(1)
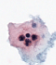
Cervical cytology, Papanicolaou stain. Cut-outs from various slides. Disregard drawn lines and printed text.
Interpretation: superficial squamous cell(s).
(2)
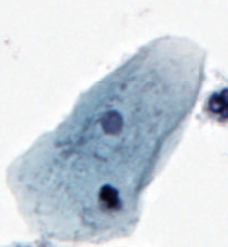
Interpretation: superficial squamous cell(s).
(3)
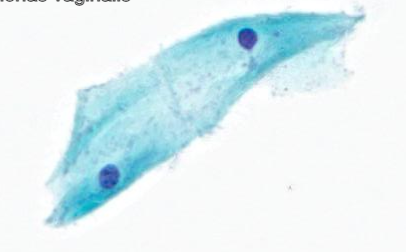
Superficial squamous cell(s). Category: normal cellular component.
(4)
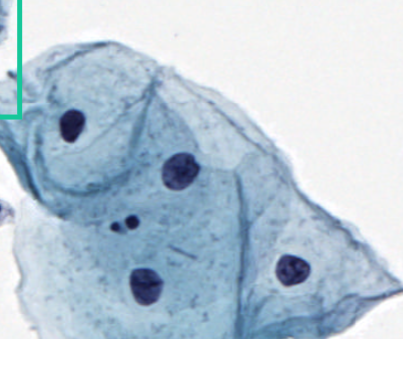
Intermediate squamous cell(s).
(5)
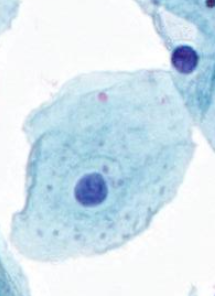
This shows intermediate squamous cell(s).
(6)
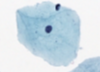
Superficial squamous cell(s). Category: normal cellular component.
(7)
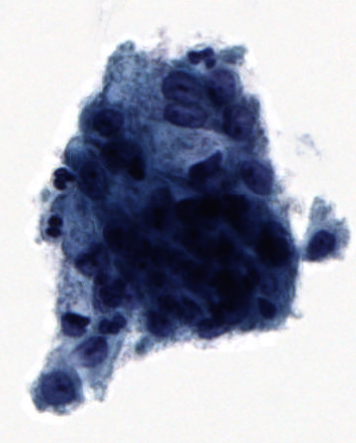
High-grade squamous intraepithelial lesion (HSIL).
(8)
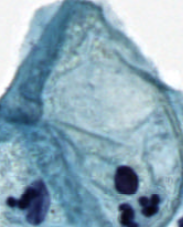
The finding here is superficial squamous cell(s).